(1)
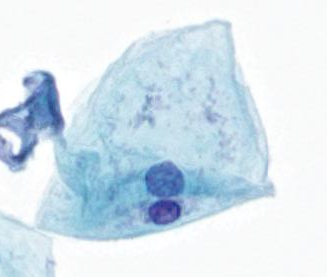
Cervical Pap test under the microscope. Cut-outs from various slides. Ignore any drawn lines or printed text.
Interpretation: intermediate squamous cell(s).
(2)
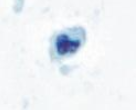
Read as polymorphonuclear neutrophil(s).